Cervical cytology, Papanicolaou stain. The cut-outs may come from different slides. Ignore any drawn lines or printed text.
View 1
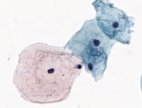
This shows superficial squamous cell(s).
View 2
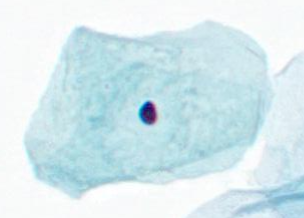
Superficial squamous cell(s). Category: normal cellular component.